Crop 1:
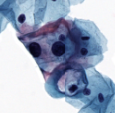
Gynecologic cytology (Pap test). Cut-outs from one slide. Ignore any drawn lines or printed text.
Low-grade squamous intraepithelial lesion (LSIL).
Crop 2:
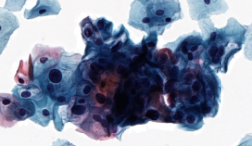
The finding here is low-grade squamous intraepithelial lesion (LSIL).